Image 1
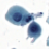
Cervical cytology, Papanicolaou stain.
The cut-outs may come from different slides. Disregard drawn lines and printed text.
This shows squamous metaplasia.
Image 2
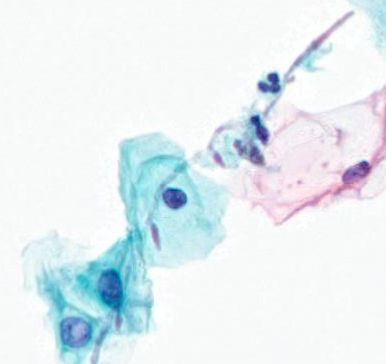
This shows Candida spp.
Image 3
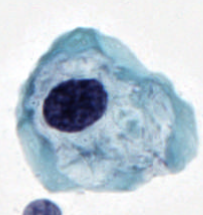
Seen here: low-grade squamous intraepithelial lesion (LSIL) (category: epithelial cell abnormality, squamous).
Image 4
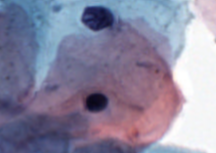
The finding here is superficial squamous cell(s).